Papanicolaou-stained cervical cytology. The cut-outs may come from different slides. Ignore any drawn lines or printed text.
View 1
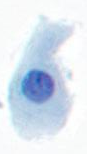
{"finding": "parabasal cell(s)", "category": "normal cellular component"}
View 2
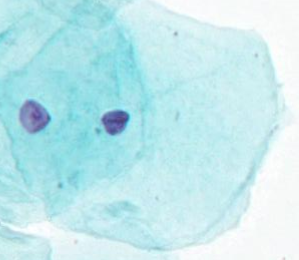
{"finding": "intermediate squamous cell(s)", "category": "normal cellular component"}